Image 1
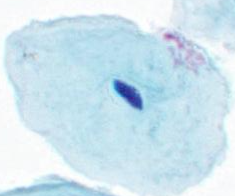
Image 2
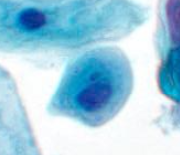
Cervical cytology, Papanicolaou stain.
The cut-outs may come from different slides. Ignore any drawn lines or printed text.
Image 1: superficial squamous cell(s)
Image 2: squamous metaplasia